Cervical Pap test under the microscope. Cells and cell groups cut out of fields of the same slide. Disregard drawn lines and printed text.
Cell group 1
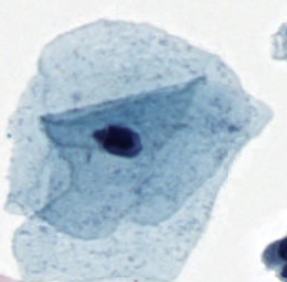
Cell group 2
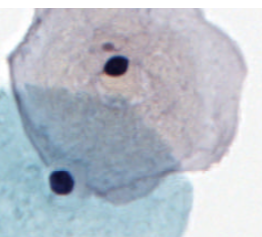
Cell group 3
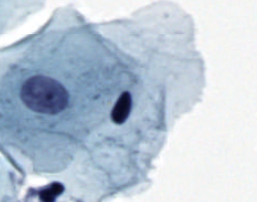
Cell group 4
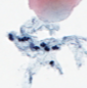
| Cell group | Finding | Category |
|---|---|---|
| 1 | intermediate squamous cell(s) | normal cellular component |
| 2 | superficial squamous cell(s) | normal cellular component |
| 3 | intermediate squamous cell(s) | normal cellular component |
| 4 | polymorphonuclear neutrophil(s) | - |